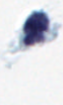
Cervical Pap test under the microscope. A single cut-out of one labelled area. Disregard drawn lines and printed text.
Finding: polymorphonuclear neutrophil(s)